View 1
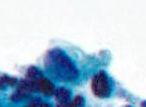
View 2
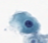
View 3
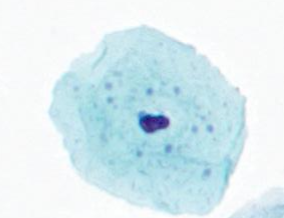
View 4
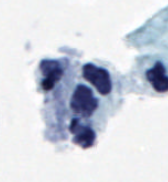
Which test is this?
Papanicolaou-stained cervical cytology.
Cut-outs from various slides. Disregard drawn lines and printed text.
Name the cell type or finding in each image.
View 1: atypical squamous cells, cannot exclude HSIL (ASC-H)
View 2: intermediate squamous cell(s)
View 3: superficial squamous cell(s)
View 4: neutrophil(s)